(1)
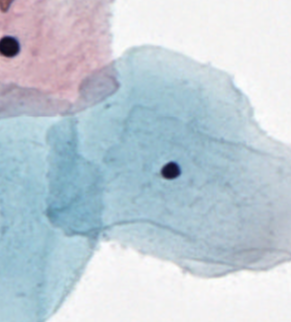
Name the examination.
Gynecologic cytology (Pap test).
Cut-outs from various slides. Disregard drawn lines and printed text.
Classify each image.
Superficial squamous cell(s). Category: normal cellular component.
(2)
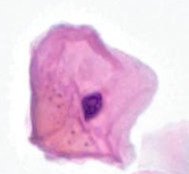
Seen here: superficial squamous cell(s) (category: normal cellular component).
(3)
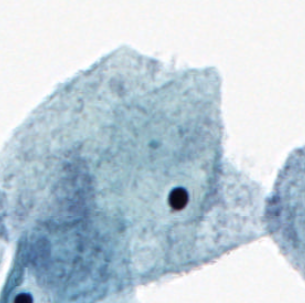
This shows shift in flora suggestive of bacterial vaginosis.